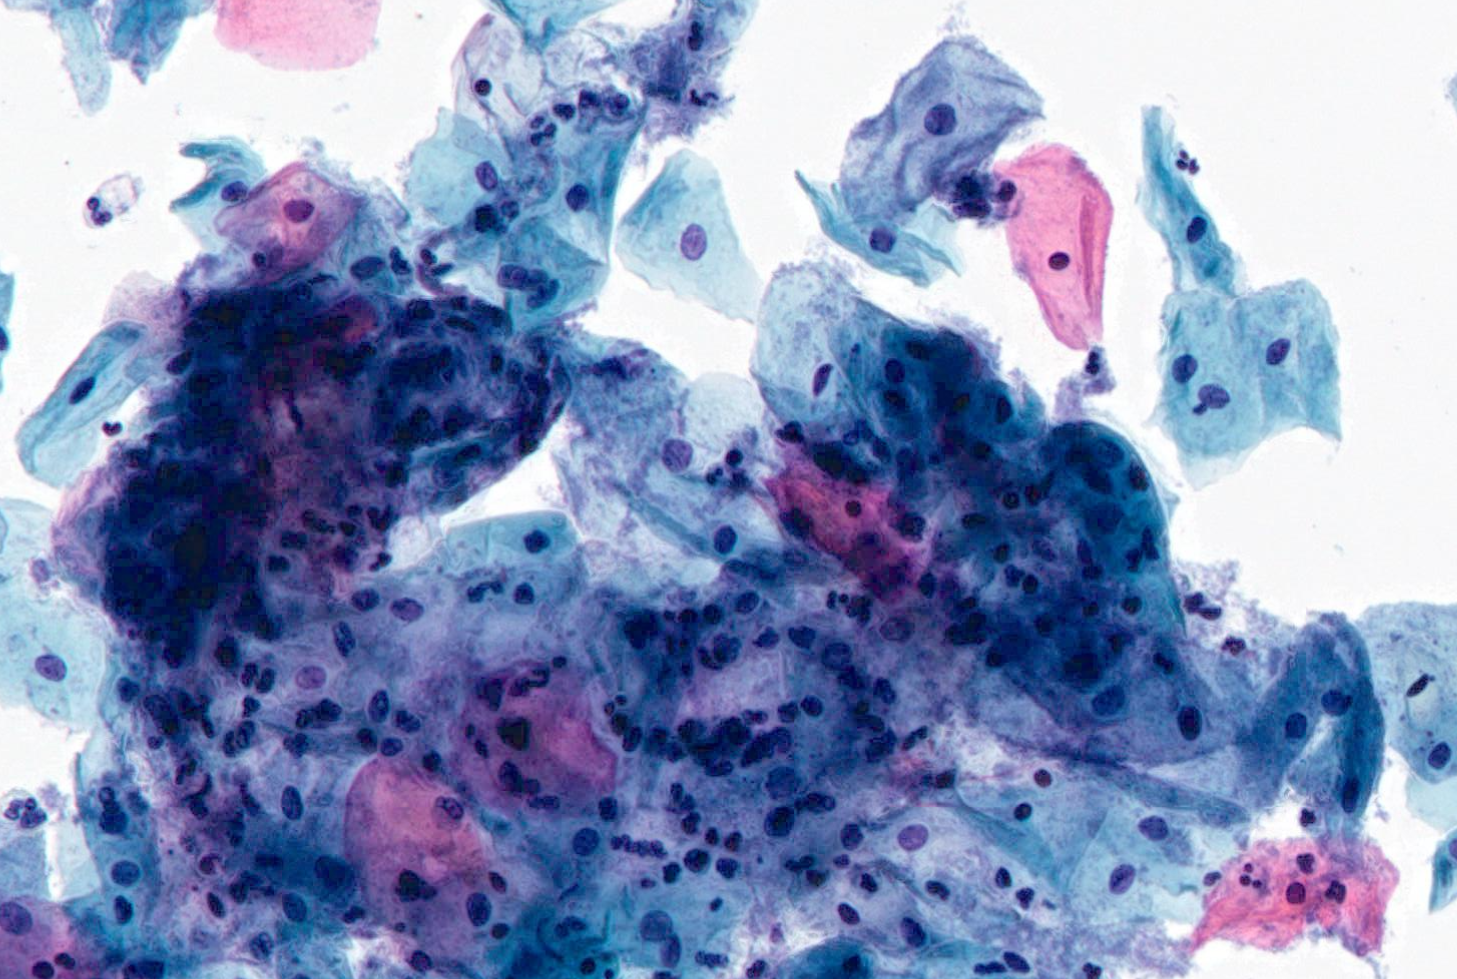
Papanicolaou-stained cervical cytology.
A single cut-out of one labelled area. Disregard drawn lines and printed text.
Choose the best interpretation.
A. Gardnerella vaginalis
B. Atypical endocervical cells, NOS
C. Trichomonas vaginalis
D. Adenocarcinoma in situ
A. Gardnerella vaginalis